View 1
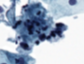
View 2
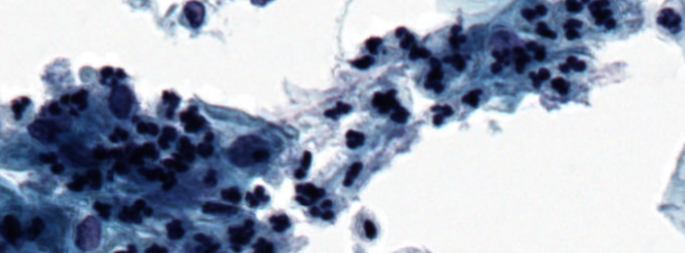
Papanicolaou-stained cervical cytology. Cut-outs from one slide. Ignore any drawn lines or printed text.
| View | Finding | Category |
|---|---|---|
| 1 | neutrophil(s) | - |
| 2 | neutrophil(s) | - |